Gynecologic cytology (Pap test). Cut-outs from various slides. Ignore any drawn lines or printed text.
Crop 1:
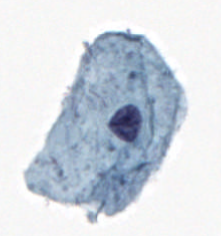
Intermediate squamous cell(s).
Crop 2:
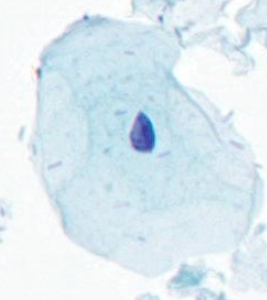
Seen here: intermediate squamous cell(s) (category: normal cellular component).
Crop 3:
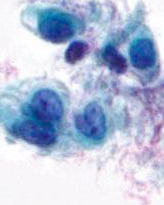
HSIL. Category: epithelial cell abnormality, squamous.
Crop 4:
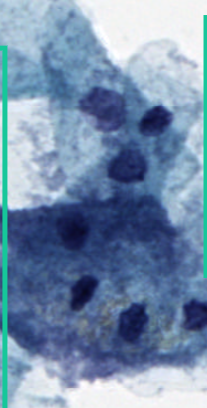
Seen here: shift in flora suggestive of bacterial vaginosis (category: organism).